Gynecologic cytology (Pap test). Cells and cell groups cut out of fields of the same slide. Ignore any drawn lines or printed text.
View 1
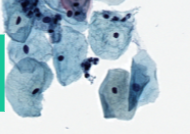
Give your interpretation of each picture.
This shows intermediate squamous cell(s).
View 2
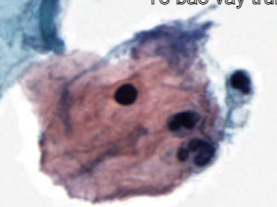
This shows superficial squamous cell(s).
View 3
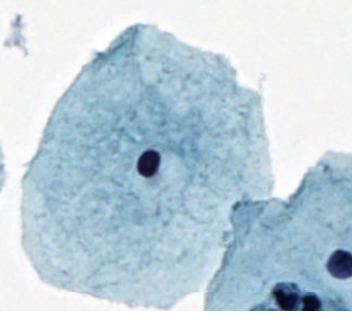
This shows intermediate squamous cell(s).
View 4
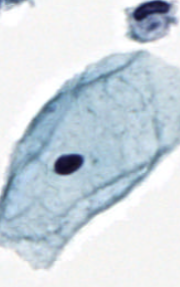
This shows intermediate squamous cell(s).